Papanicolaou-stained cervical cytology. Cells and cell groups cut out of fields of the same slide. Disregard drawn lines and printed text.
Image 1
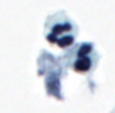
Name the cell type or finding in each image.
Read as neutrophil(s).
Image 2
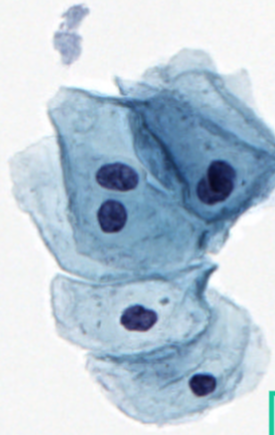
Intermediate squamous cell(s). Category: normal cellular component.
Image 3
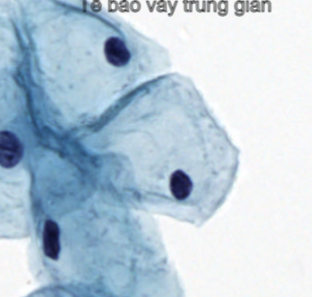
Read as intermediate squamous cell(s).
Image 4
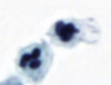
This shows neutrophil(s).
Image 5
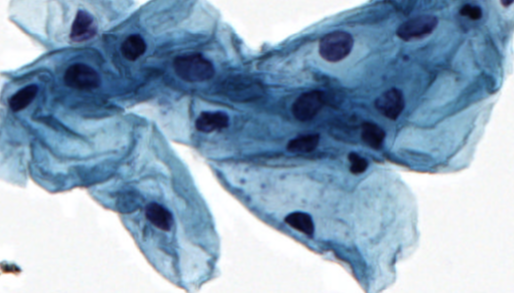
The finding here is intermediate squamous cell(s).